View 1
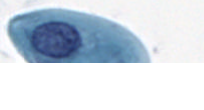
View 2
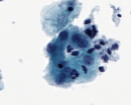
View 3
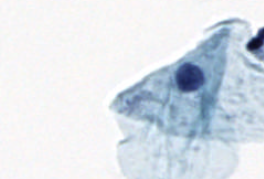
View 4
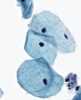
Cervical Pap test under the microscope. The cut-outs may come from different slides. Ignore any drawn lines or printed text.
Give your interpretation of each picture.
View 1: parabasal cell(s)
View 2: squamous metaplasia
View 3: intermediate squamous cell(s)
View 4: superficial squamous cell(s)